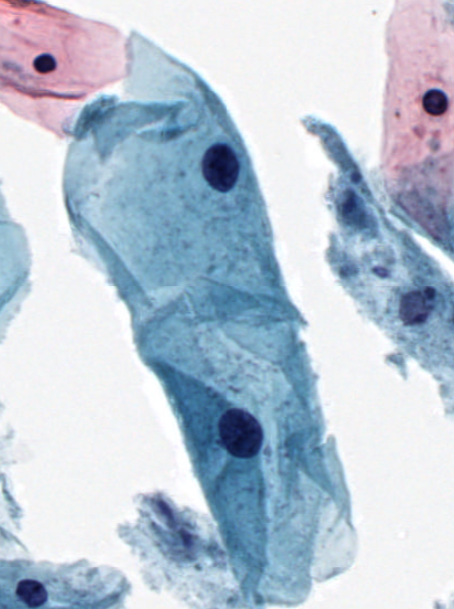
Pap test, light microscopy.
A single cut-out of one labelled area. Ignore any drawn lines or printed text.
{"finding": "intermediate squamous cell(s)", "category": "normal cellular component"}